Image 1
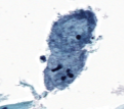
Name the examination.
Papanicolaou-stained cervical cytology.
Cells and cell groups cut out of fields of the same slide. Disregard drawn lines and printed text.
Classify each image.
Interpretation: shift in flora suggestive of bacterial vaginosis.
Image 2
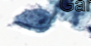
Seen here: shift in flora suggestive of bacterial vaginosis (category: organism).
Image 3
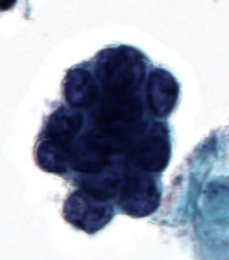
This shows atypical glandular cells, favor neoplastic.
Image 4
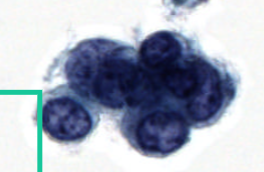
Seen here: atypical endocervical cells, favor neoplastic (category: epithelial cell abnormality, glandular).
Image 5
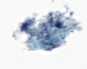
The finding here is shift in flora suggestive of bacterial vaginosis.
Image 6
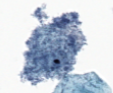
This shows shift in flora suggestive of bacterial vaginosis.
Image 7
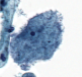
The finding here is shift in flora suggestive of bacterial vaginosis.
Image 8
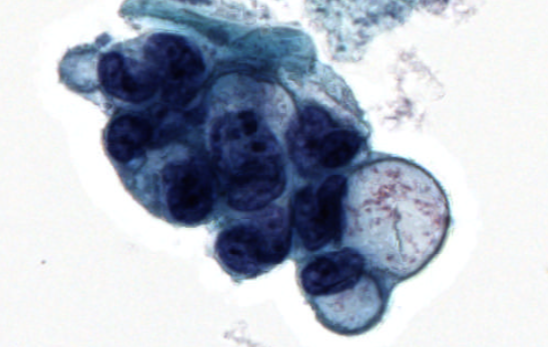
The finding here is atypical endocervical cells, favor neoplastic.